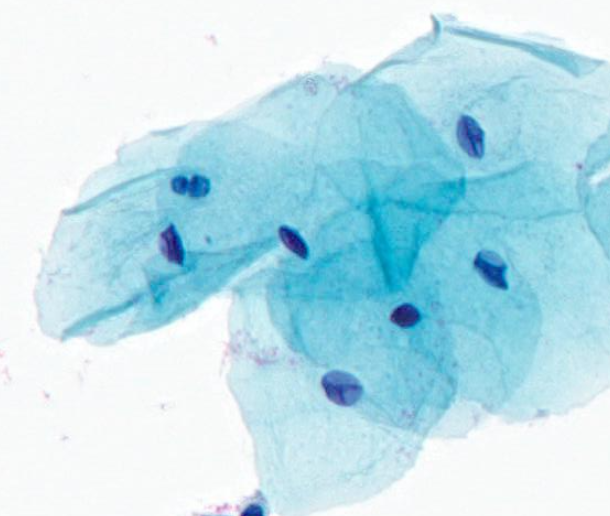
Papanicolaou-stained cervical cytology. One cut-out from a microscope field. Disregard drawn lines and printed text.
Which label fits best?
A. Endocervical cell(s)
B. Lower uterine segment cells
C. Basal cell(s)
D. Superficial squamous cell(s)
D. Superficial squamous cell(s)